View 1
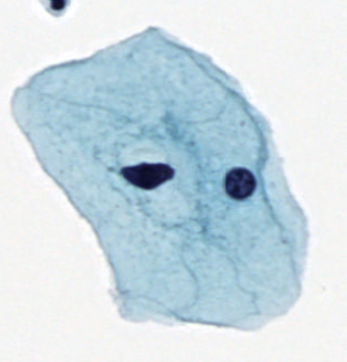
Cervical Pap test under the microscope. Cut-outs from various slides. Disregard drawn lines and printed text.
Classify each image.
This shows intermediate squamous cell(s).
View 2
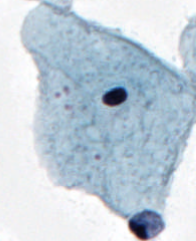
Interpretation: superficial squamous cell(s).
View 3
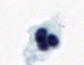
Neutrophil(s).
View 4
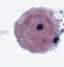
This shows superficial squamous cell(s).
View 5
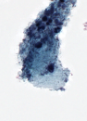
The finding here is shift in flora suggestive of bacterial vaginosis.
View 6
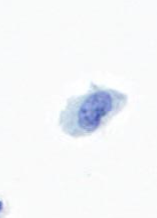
Interpretation: histiocyte(s).
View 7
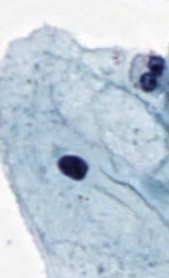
Read as superficial squamous cell(s).
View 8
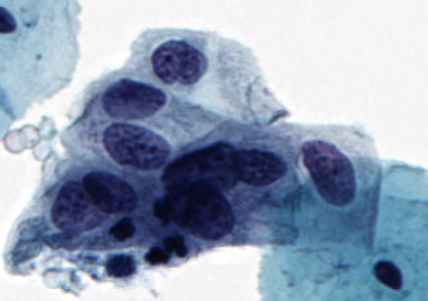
Read as ASC-H.